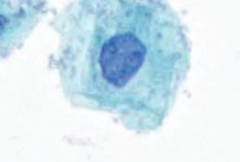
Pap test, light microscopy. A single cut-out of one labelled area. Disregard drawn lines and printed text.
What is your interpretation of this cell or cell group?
Low-grade squamous intraepithelial lesion (LSIL). Category: epithelial cell abnormality, squamous.